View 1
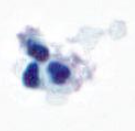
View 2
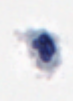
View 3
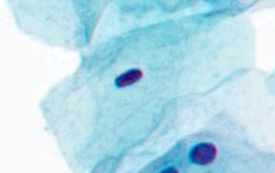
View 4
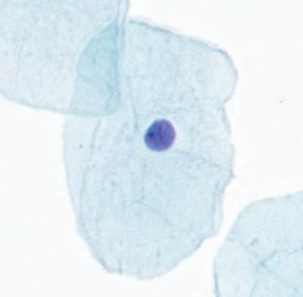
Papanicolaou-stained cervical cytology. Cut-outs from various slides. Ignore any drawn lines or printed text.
{"view_1": "neutrophil(s)", "view_2": "neutrophil(s)", "view_3": "superficial squamous cell(s)", "view_4": "intermediate squamous cell(s)"}